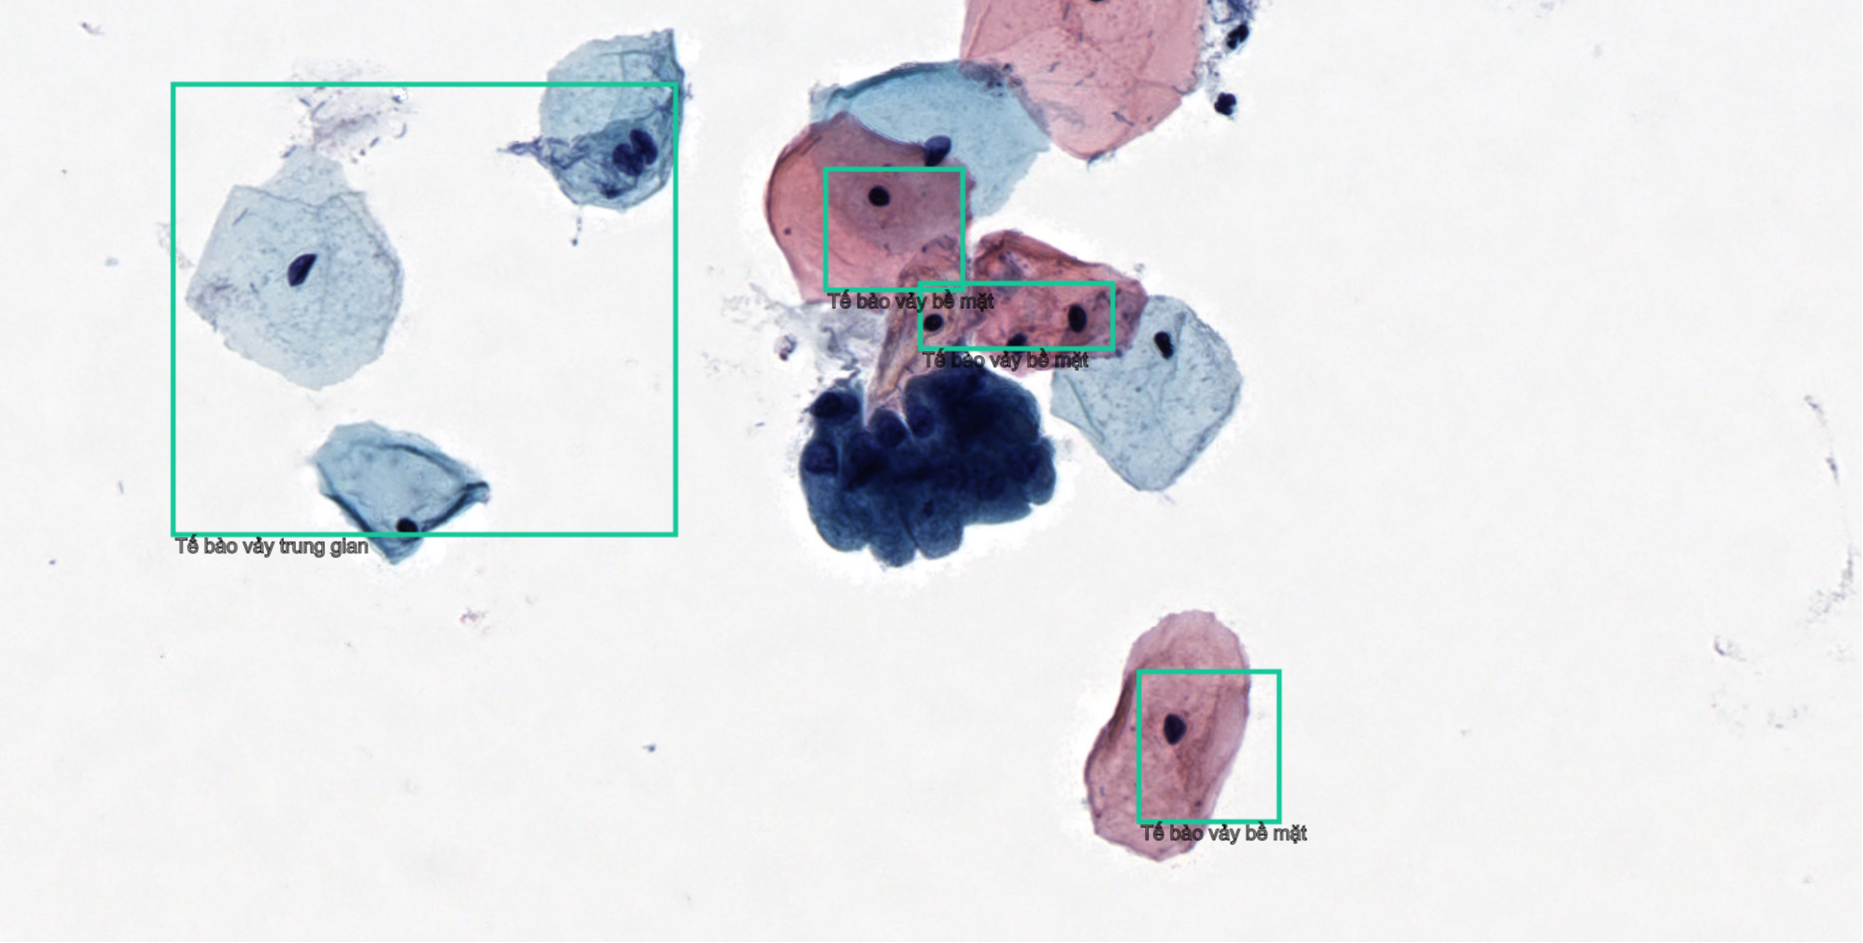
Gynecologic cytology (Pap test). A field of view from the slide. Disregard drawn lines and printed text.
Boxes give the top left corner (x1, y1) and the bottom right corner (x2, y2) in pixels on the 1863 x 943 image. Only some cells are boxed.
Intermediate squamous cell(s) at x1=164, y1=111, x2=484, y2=416
Intermediate squamous cell(s) at x1=276, y1=398, x2=536, y2=593
Intermediate squamous cell(s) at x1=519, y1=35, x2=703, y2=212
Superficial squamous cell(s) at x1=735, y1=92, x2=1007, y2=335
Endocervical cell(s) at x1=751, y1=350, x2=1108, y2=578
Superficial squamous cell(s) at x1=1070, y1=591, x2=1248, y2=908